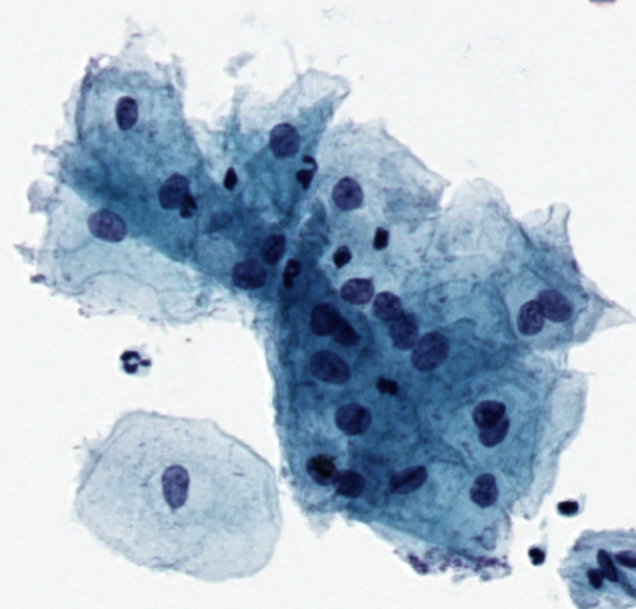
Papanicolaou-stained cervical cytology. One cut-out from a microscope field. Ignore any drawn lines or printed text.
Finding: squamous cell(s) with repair
Category: non-neoplastic finding